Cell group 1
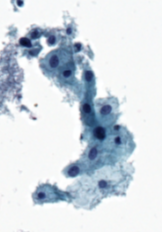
Papanicolaou-stained cervical cytology.
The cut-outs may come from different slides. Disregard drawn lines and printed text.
Parabasal cell(s). Category: normal cellular component.
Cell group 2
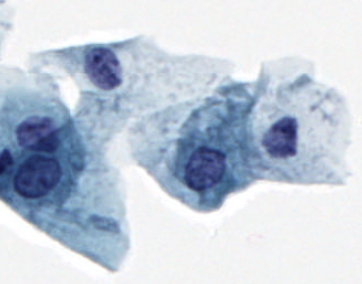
Read as intermediate squamous cell(s).
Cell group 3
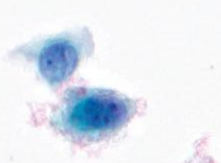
The finding here is HSIL.
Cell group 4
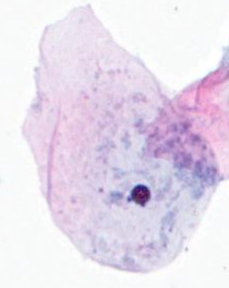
The finding here is superficial squamous cell(s).
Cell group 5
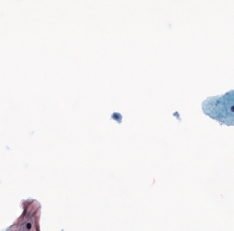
Read as Trichomonas vaginalis.
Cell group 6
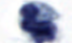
Read as polymorphonuclear neutrophil(s).